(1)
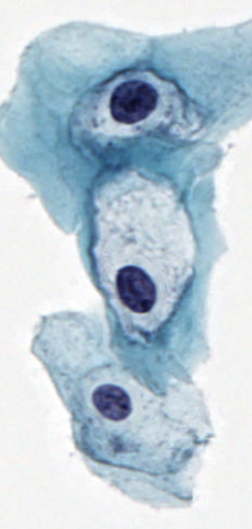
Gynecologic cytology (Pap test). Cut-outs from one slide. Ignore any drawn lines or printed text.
Finding: LSIL
Category: epithelial cell abnormality, squamous
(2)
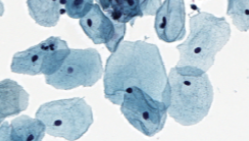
Finding: intermediate squamous cell(s)
Category: normal cellular component
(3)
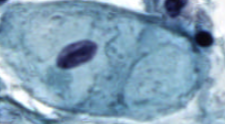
Finding: intermediate squamous cell(s)
Category: normal cellular component